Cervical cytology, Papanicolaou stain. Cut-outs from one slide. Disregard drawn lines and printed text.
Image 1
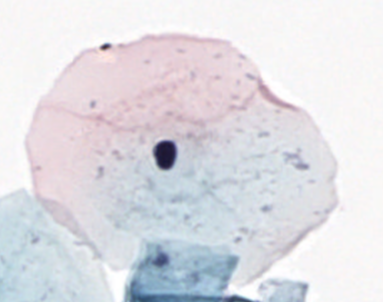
Seen here: superficial squamous cell(s) (category: normal cellular component).
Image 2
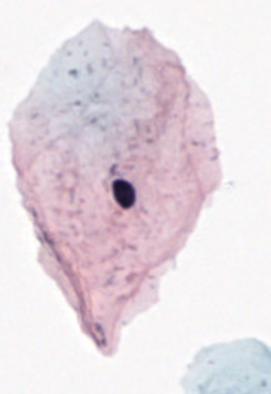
Interpretation: superficial squamous cell(s).
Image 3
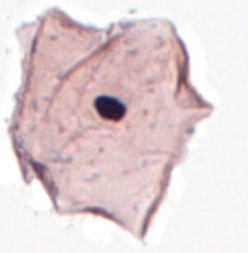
Superficial squamous cell(s). Category: normal cellular component.
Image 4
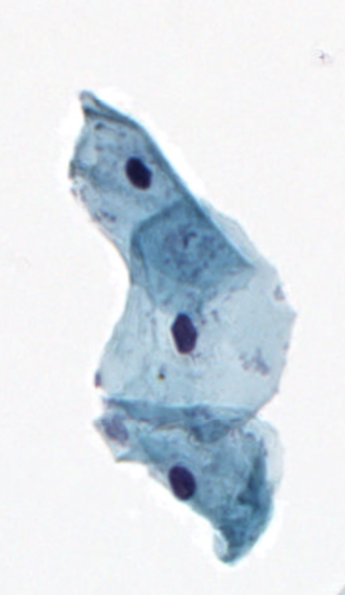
The finding here is superficial squamous cell(s).